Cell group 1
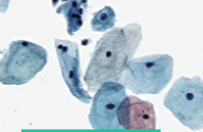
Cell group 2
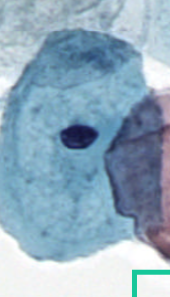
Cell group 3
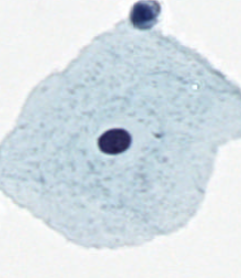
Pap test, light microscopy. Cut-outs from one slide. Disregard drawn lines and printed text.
Cell group 1: intermediate squamous cell(s)
Cell group 2: intermediate squamous cell(s)
Cell group 3: intermediate squamous cell(s)